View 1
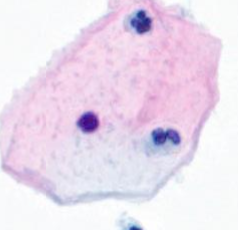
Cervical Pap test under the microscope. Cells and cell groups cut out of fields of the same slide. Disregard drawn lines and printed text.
Finding: superficial squamous cell(s)
Category: normal cellular component
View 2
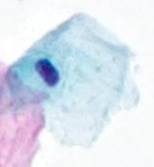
Finding: superficial squamous cell(s)
Category: normal cellular component
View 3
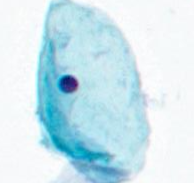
Finding: superficial squamous cell(s)
Category: normal cellular component
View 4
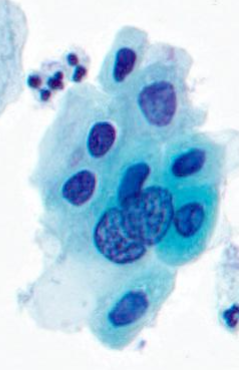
Finding: LSIL
Category: epithelial cell abnormality, squamous
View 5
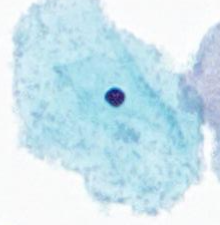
Finding: superficial squamous cell(s)
Category: normal cellular component